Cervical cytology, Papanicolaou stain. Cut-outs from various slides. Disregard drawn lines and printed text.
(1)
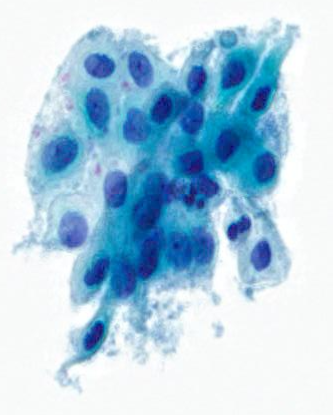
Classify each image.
Squamous metaplasia.
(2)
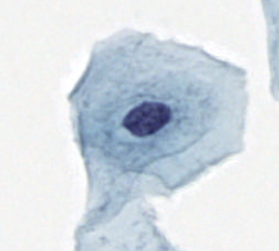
The finding here is intermediate squamous cell(s).
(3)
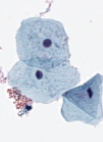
Read as intermediate squamous cell(s).
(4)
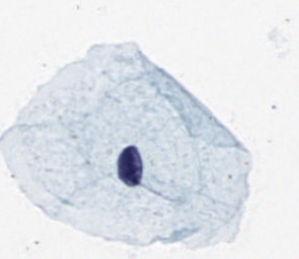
This shows intermediate squamous cell(s).
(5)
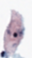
This shows superficial squamous cell(s).
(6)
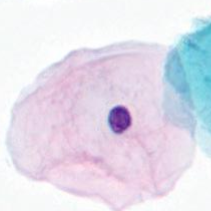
Read as superficial squamous cell(s).
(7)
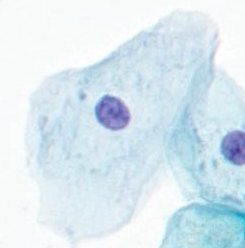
The finding here is intermediate squamous cell(s).
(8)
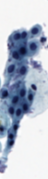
This shows atypical squamous cells, cannot exclude HSIL (ASC-H).